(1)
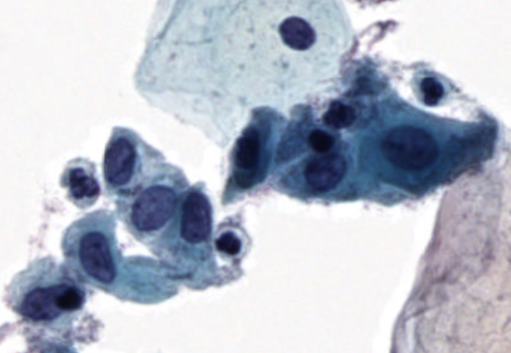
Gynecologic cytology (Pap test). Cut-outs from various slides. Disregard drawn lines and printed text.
Finding: ASC-H
Category: epithelial cell abnormality, squamous
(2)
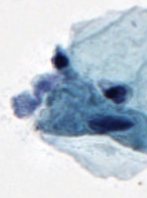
Finding: intermediate squamous cell(s)
Category: normal cellular component
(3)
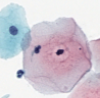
Finding: superficial squamous cell(s)
Category: normal cellular component
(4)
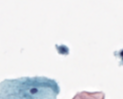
Finding: Trichomonas vaginalis
Category: organism